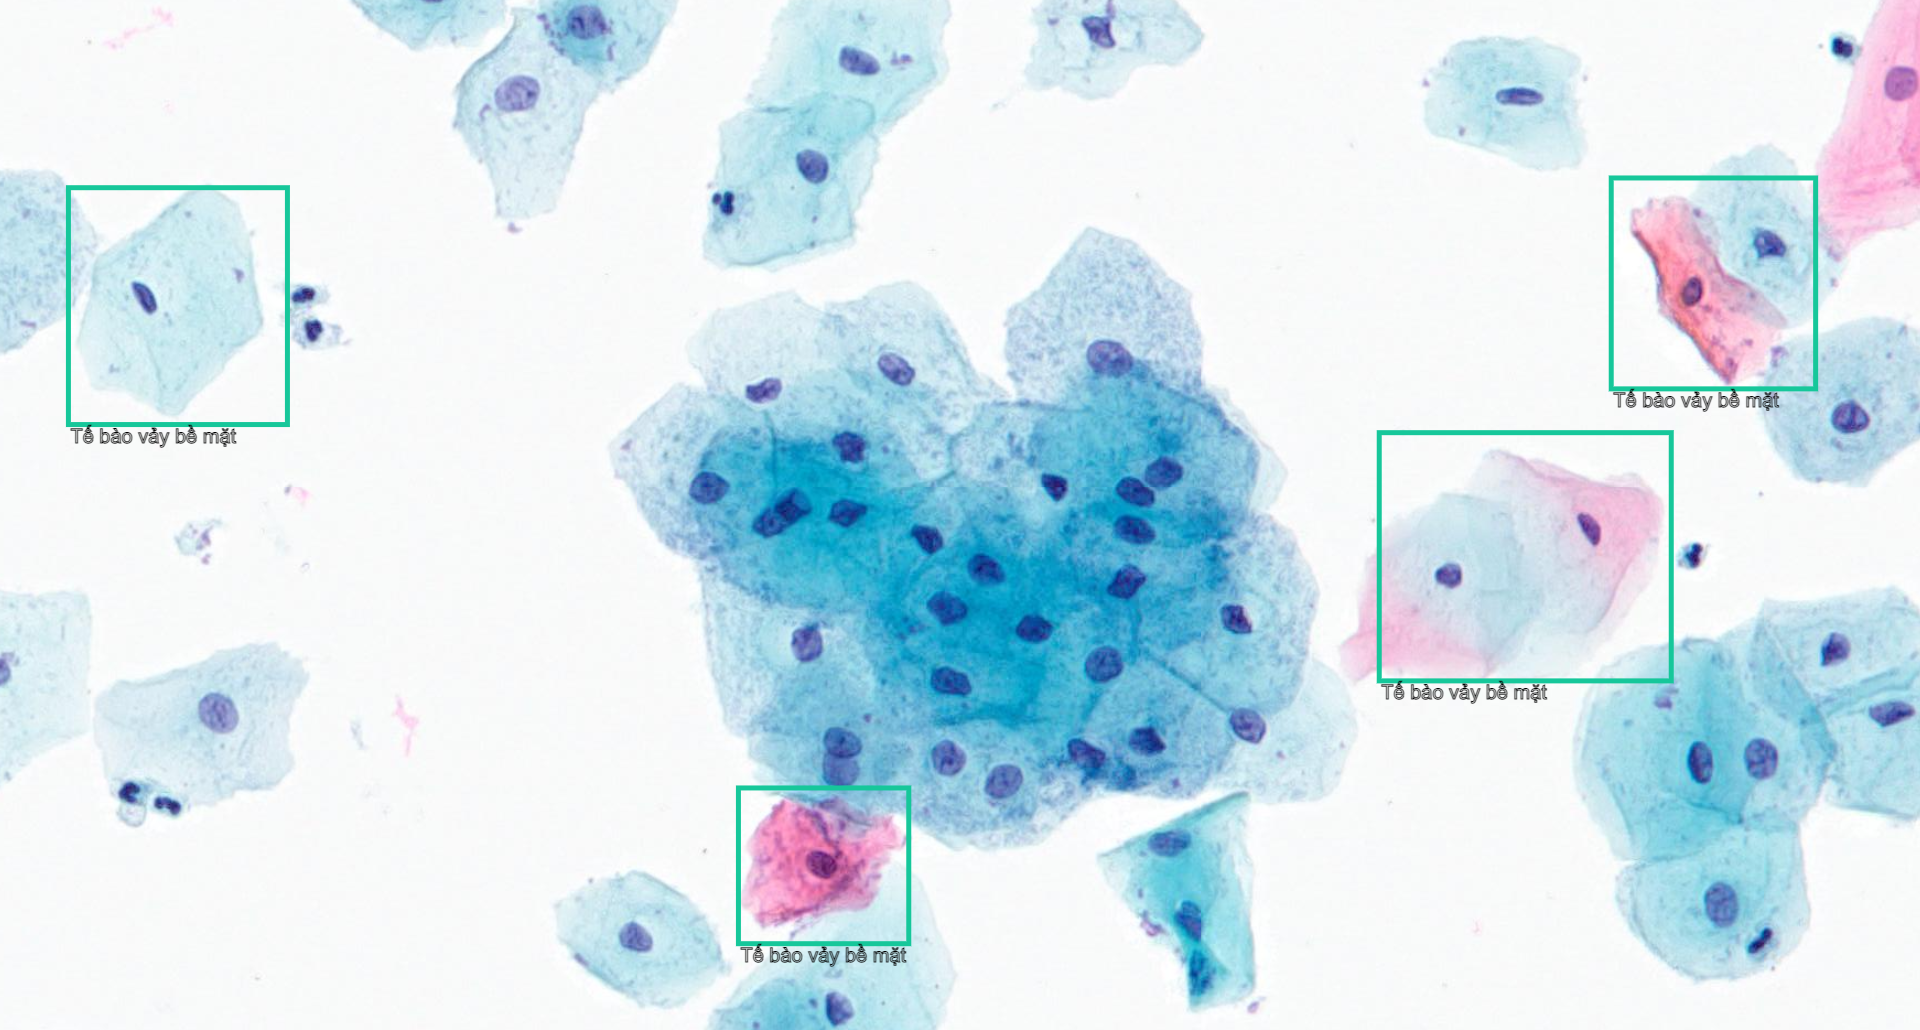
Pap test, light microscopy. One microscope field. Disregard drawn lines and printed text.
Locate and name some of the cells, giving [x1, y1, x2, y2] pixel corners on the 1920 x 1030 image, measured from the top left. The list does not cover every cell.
Superficial squamous cell(s) at [68, 188, 287, 425]
ASC-US at [670, 760, 927, 985]
Gardnerella vaginalis at [701, 300, 1232, 704]
Superficial squamous cell(s) at [738, 788, 909, 944]
Superficial squamous cell(s) at [1311, 437, 1692, 735]
Superficial squamous cell(s) at [1379, 433, 1671, 681]
Superficial squamous cell(s) at [1581, 130, 1807, 424]
Superficial squamous cell(s) at [1611, 178, 1816, 389]